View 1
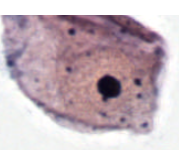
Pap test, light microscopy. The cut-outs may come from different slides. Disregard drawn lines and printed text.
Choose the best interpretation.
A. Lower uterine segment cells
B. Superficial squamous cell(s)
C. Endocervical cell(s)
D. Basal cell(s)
B. Superficial squamous cell(s)
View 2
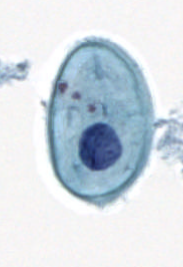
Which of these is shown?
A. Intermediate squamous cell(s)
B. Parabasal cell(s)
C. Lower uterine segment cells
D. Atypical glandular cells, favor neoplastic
B. Parabasal cell(s)
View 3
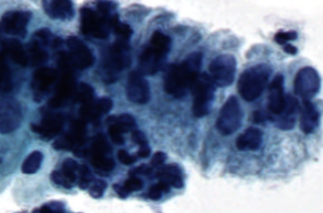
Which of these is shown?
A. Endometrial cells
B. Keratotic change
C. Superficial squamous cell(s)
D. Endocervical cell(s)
D. Endocervical cell(s)